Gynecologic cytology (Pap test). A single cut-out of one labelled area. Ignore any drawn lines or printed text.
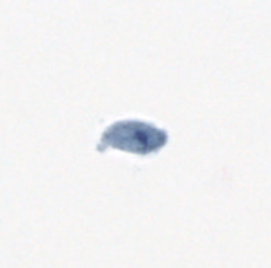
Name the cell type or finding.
The finding here is Trichomonas vaginalis.